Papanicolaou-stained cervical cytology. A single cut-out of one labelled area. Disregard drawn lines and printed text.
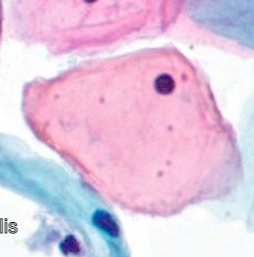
Superficial squamous cell(s).